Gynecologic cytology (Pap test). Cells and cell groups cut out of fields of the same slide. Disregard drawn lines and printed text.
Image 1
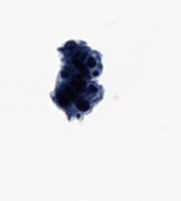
LSIL.
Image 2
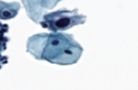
Read as LSIL.
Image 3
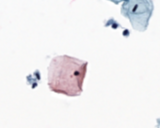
Read as superficial squamous cell(s).
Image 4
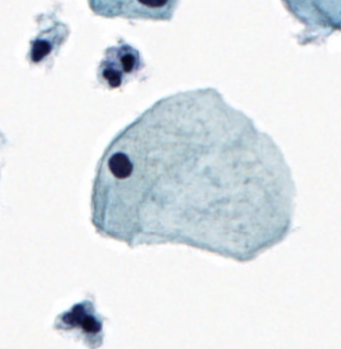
Interpretation: superficial squamous cell(s).